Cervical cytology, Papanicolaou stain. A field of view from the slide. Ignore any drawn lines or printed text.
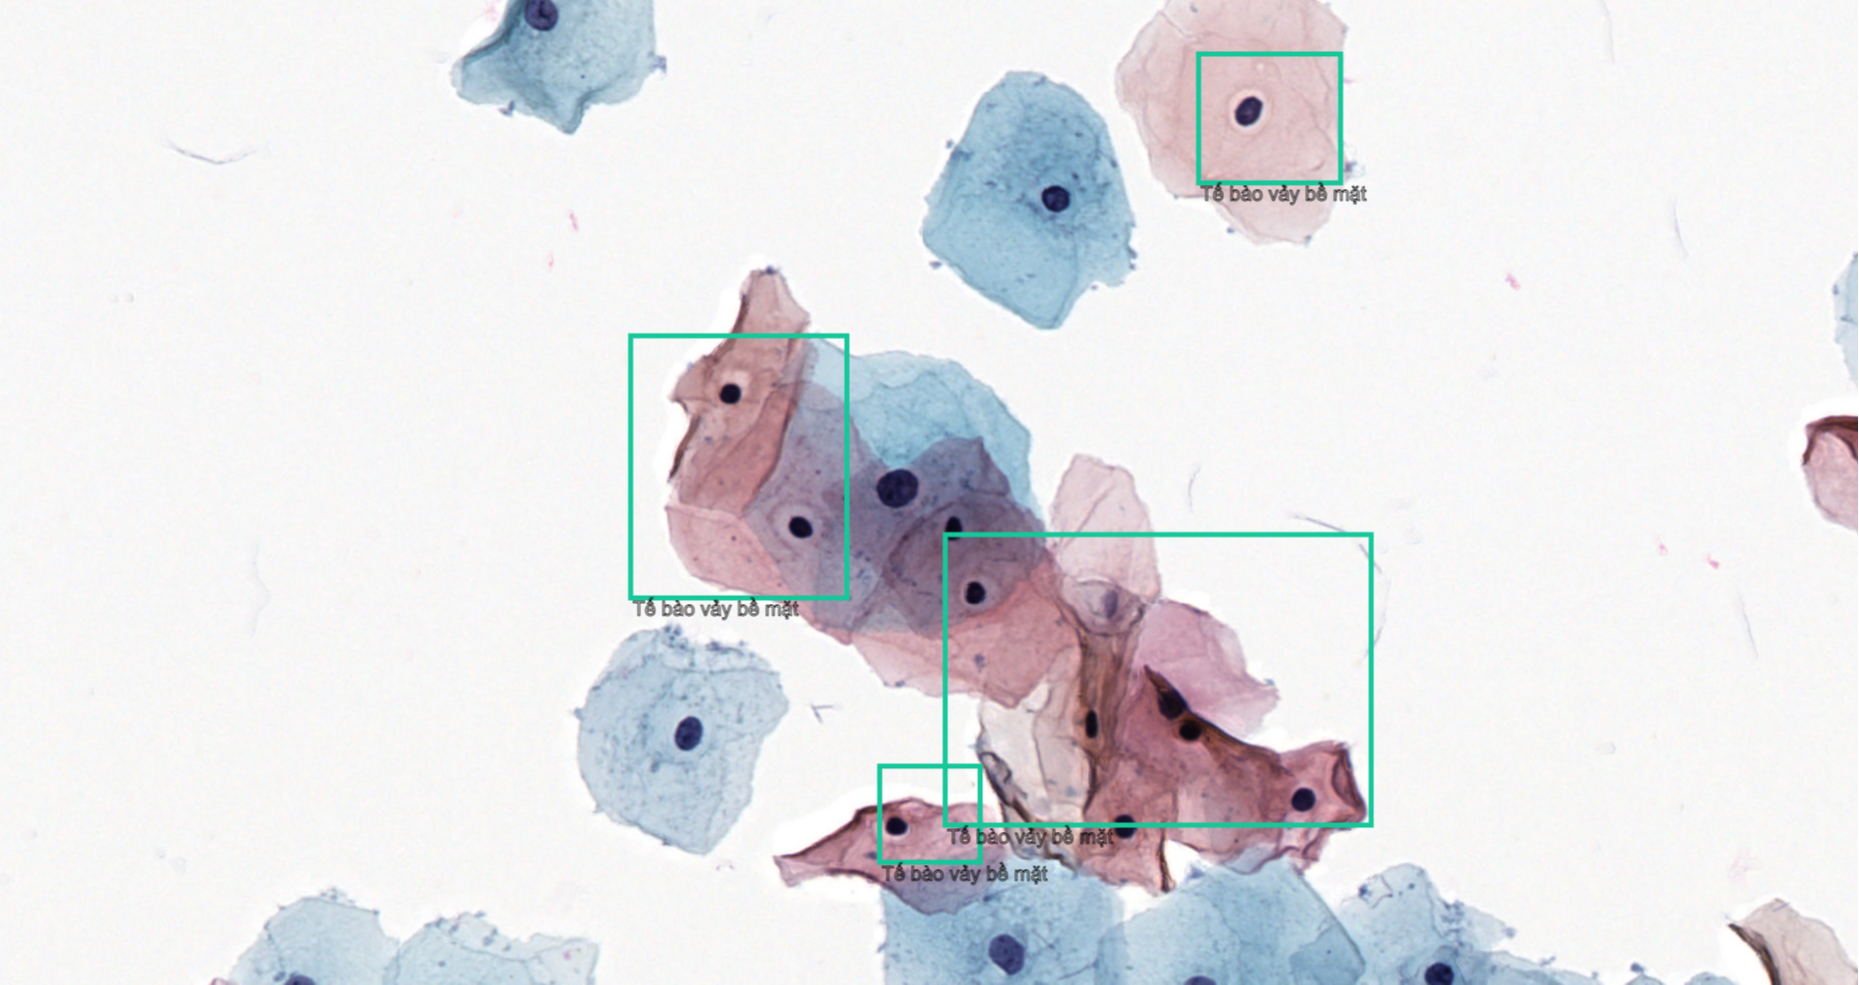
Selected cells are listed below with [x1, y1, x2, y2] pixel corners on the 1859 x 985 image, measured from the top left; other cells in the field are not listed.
Intermediate squamous cell(s) at [566, 598, 832, 887]
Superficial squamous cell(s) at [614, 221, 830, 535]
Intermediate squamous cell(s) at [887, 30, 1210, 369]
Superficial squamous cell(s) at [1120, 647, 1396, 893]